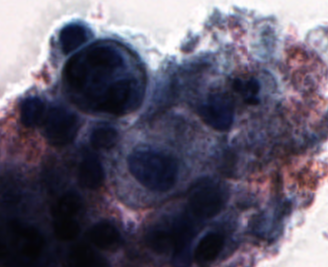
Cervical cytology, Papanicolaou stain.
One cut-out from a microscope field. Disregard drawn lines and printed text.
Squamous cell carcinoma.